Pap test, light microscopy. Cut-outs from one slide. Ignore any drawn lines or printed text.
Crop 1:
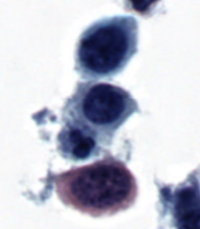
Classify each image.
High-grade squamous intraepithelial lesion (HSIL).
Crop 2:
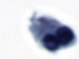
Endocervical cell(s). Category: normal cellular component.
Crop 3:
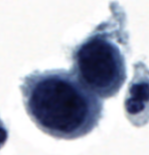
This shows high-grade squamous intraepithelial lesion (HSIL).
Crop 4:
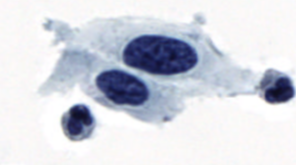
Read as atypical squamous cells, cannot exclude HSIL (ASC-H).
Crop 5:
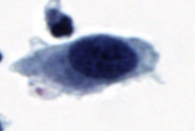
High-grade squamous intraepithelial lesion (HSIL). Category: epithelial cell abnormality, squamous.
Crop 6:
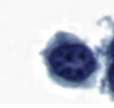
Seen here: high-grade squamous intraepithelial lesion (HSIL) (category: epithelial cell abnormality, squamous).